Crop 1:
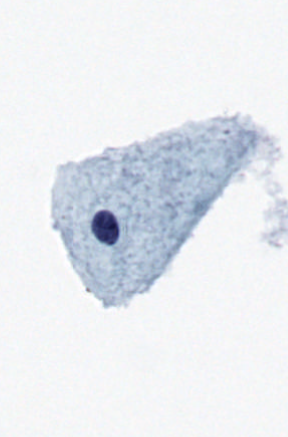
Papanicolaou-stained cervical cytology.
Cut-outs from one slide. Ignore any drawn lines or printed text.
Shift in flora suggestive of bacterial vaginosis. Category: organism.
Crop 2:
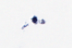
Neutrophil(s).
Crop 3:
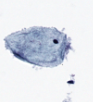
This shows shift in flora suggestive of bacterial vaginosis.
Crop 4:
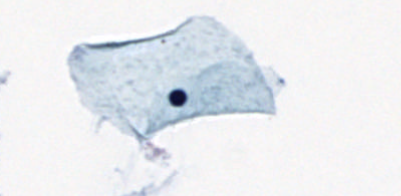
The finding here is superficial squamous cell(s).
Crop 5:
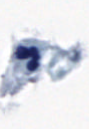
Interpretation: neutrophil(s).
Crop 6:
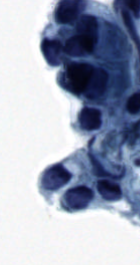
The finding here is endocervical glandular cell(s).